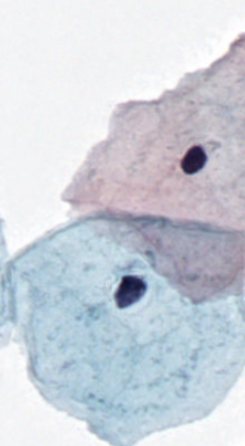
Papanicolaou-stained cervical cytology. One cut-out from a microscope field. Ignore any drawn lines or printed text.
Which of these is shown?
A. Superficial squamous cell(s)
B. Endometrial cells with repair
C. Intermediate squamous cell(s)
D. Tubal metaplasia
A. Superficial squamous cell(s)